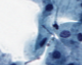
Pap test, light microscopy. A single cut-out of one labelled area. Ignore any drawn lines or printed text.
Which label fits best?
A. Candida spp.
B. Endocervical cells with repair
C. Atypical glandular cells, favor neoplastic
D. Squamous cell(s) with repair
A. Candida spp.